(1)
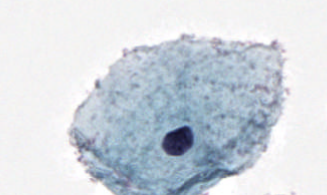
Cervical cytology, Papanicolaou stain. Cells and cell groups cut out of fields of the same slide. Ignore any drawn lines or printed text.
Finding: superficial squamous cell(s)
Category: normal cellular component
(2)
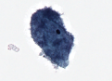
Finding: Gardnerella vaginalis (shift in flora suggestive of bacterial vaginosis)
Category: organism
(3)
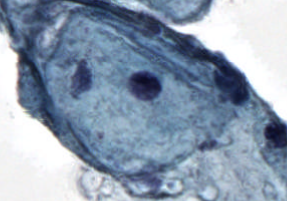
Finding: superficial squamous cell(s)
Category: normal cellular component